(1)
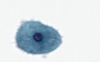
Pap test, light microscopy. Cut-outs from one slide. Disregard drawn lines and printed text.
Squamous metaplasia. Category: non-neoplastic finding.
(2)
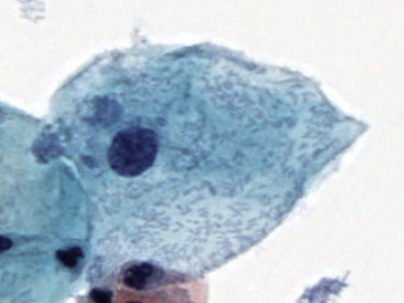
This shows intermediate squamous cell(s).
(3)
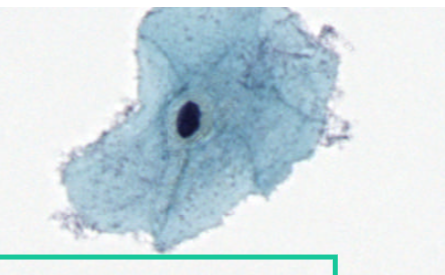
Superficial squamous cell(s).
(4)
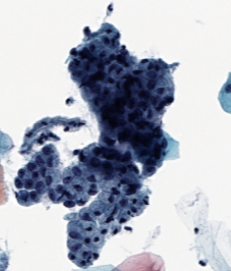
The finding here is endocervical cell(s).
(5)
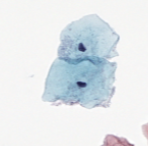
Seen here: intermediate squamous cell(s) (category: normal cellular component).